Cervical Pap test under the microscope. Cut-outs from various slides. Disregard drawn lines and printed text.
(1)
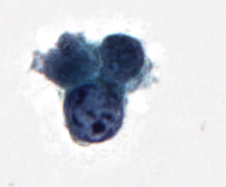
This shows high-grade squamous intraepithelial lesion (HSIL).
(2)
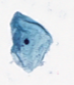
Superficial squamous cell(s).
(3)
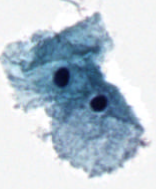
Seen here: superficial squamous cell(s) (category: normal cellular component).
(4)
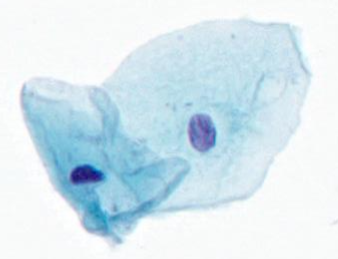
Intermediate squamous cell(s). Category: normal cellular component.
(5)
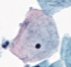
Gardnerella vaginalis (shift in flora suggestive of bacterial vaginosis). Category: organism.
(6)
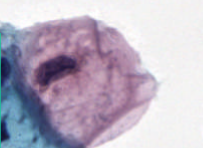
Read as superficial squamous cell(s).
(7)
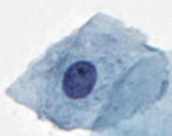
Interpretation: intermediate squamous cell(s).
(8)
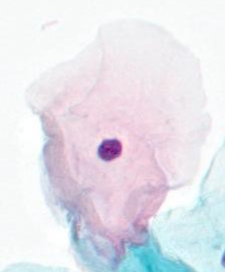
The finding here is superficial squamous cell(s).